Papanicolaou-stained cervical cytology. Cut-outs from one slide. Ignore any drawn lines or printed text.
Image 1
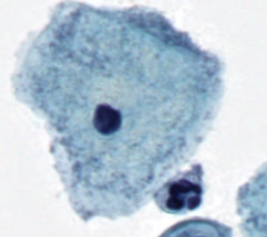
This shows intermediate squamous cell(s).
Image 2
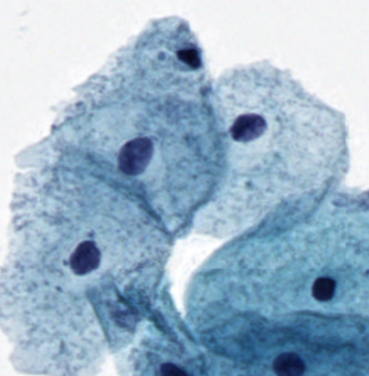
Intermediate squamous cell(s).
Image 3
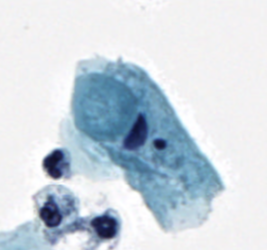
Intermediate squamous cell(s).